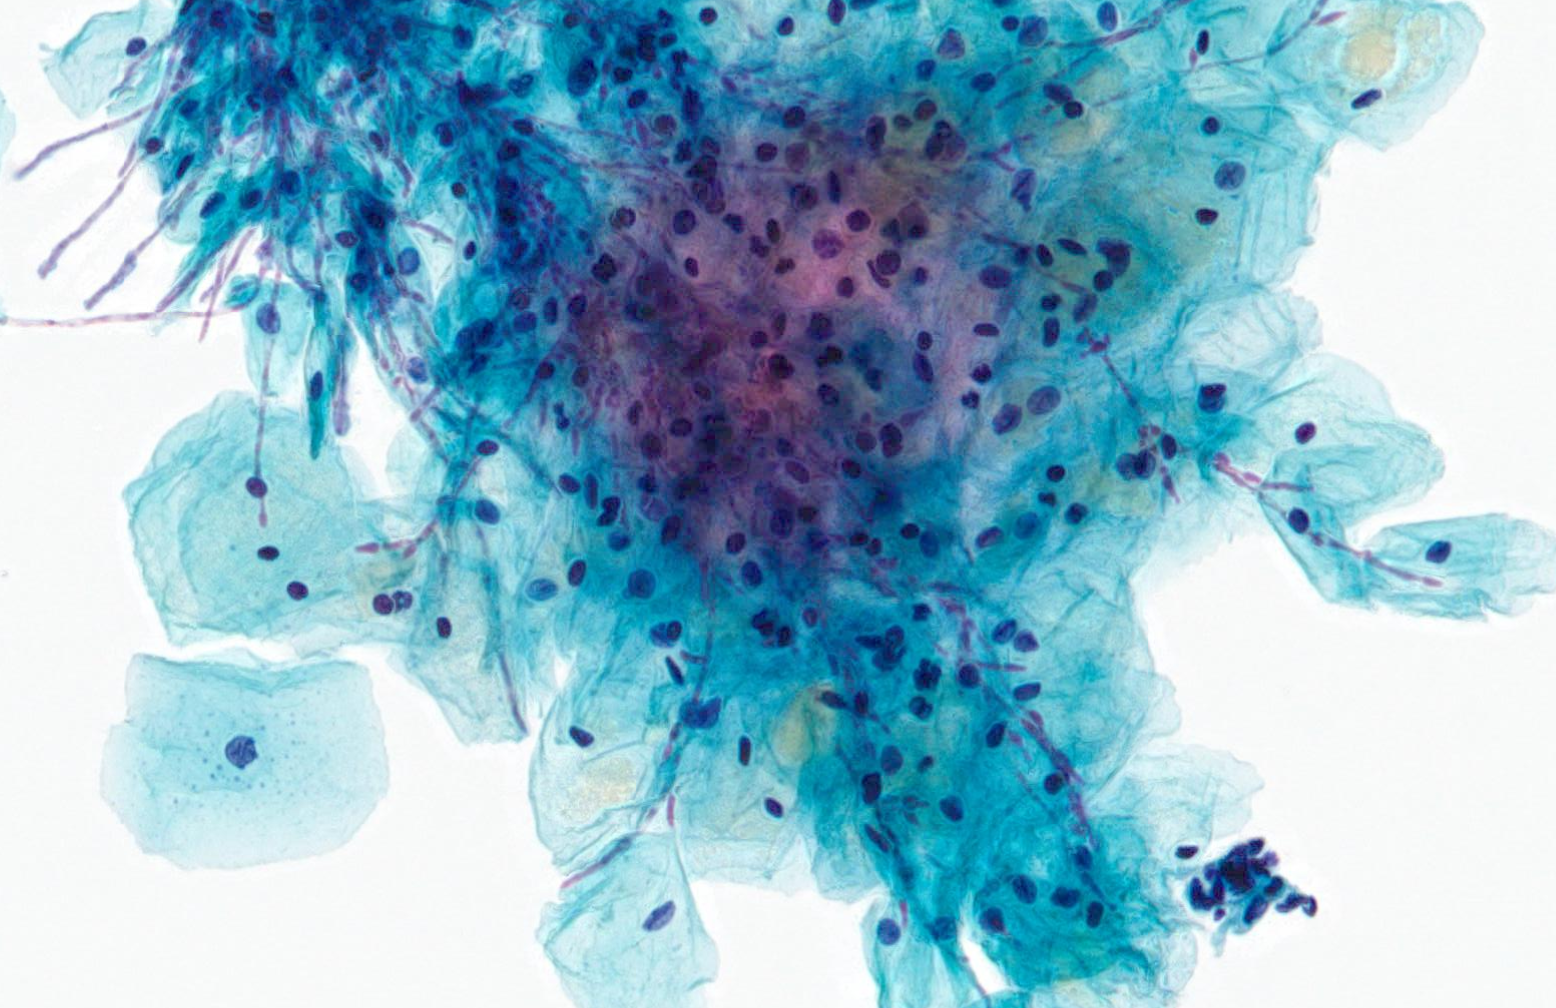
Papanicolaou-stained cervical cytology.
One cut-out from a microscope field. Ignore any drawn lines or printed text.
This shows Candida spp.